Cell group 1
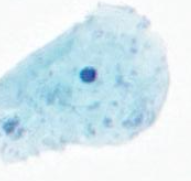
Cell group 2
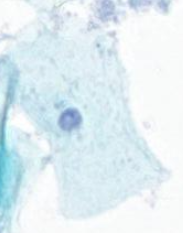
Gynecologic cytology (Pap test).
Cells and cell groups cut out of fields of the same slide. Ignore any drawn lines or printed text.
Cell group 1: superficial squamous cell(s)
Cell group 2: intermediate squamous cell(s)